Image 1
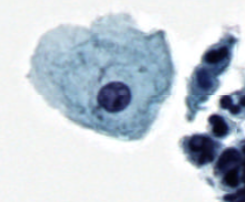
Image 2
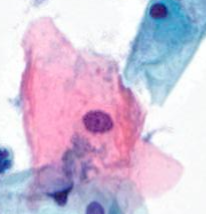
Cervical cytology, Papanicolaou stain.
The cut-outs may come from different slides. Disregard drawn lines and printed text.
Image 1: intermediate squamous cell(s)
Image 2: superficial squamous cell(s)